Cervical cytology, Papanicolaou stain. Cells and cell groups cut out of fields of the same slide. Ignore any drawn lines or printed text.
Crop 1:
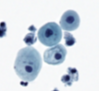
The finding here is squamous metaplasia.
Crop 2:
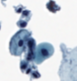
Squamous metaplasia. Category: non-neoplastic finding.
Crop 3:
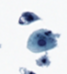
Squamous metaplasia. Category: non-neoplastic finding.
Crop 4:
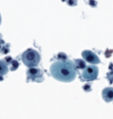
Squamous metaplasia.